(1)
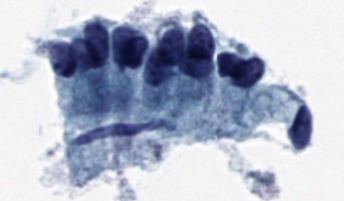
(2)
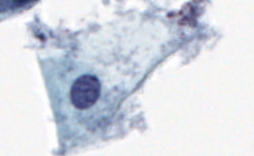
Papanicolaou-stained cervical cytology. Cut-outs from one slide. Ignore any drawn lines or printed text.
Image 1: endocervical glandular cell(s)
Image 2: intermediate squamous cell(s)